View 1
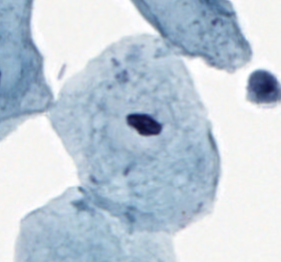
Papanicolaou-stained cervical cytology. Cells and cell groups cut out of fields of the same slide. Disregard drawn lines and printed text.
Intermediate squamous cell(s). Category: normal cellular component.
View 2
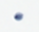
Read as Trichomonas vaginalis.
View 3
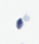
Seen here: Trichomonas vaginalis (category: organism).
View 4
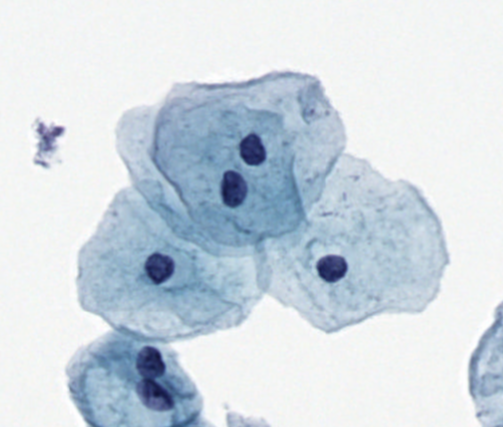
Read as intermediate squamous cell(s).